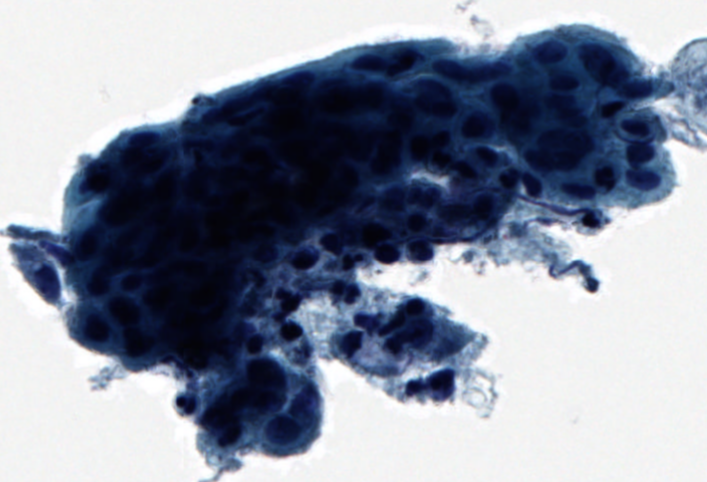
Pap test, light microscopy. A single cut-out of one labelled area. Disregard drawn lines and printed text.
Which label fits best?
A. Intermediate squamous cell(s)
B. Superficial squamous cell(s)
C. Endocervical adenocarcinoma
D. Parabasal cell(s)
D. Parabasal cell(s)